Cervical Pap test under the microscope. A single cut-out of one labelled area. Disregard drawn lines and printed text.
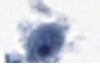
Trichomonas vaginalis.